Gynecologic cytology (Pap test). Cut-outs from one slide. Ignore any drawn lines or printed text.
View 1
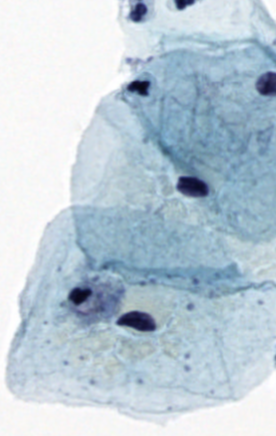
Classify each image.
Interpretation: superficial squamous cell(s).
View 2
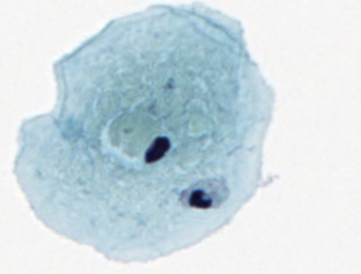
This shows superficial squamous cell(s).
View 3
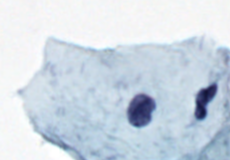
Intermediate squamous cell(s). Category: normal cellular component.
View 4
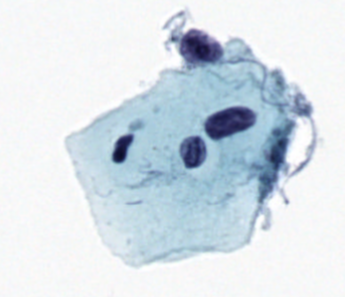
Interpretation: intermediate squamous cell(s).
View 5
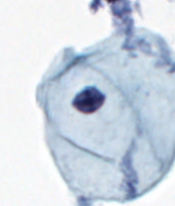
The finding here is intermediate squamous cell(s).
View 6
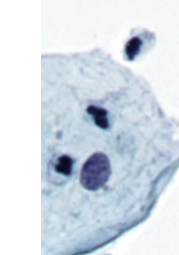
The finding here is intermediate squamous cell(s).